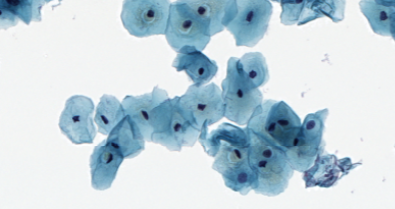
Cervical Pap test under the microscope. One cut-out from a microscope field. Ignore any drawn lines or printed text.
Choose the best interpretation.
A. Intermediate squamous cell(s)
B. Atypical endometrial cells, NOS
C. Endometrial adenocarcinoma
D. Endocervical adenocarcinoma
A. Intermediate squamous cell(s)